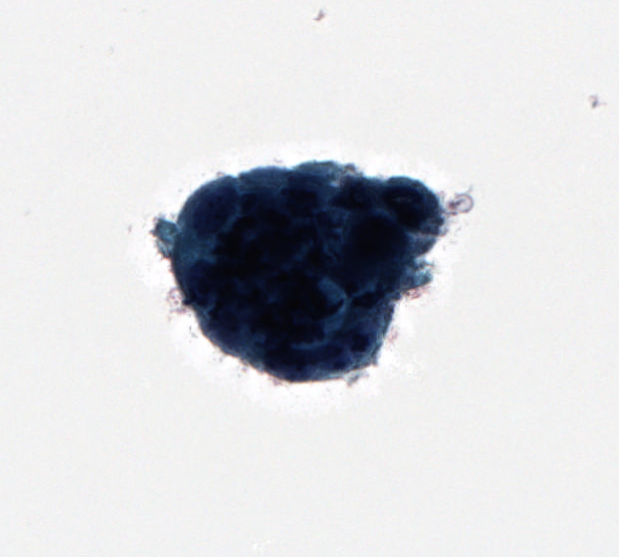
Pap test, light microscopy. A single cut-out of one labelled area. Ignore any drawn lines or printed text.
Atypical glandular cells, NOS. Category: epithelial cell abnormality, glandular.